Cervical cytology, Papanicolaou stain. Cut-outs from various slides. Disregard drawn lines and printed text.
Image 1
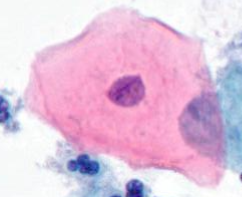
The finding here is superficial squamous cell(s).
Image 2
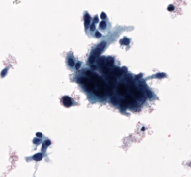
Read as squamous cell carcinoma.
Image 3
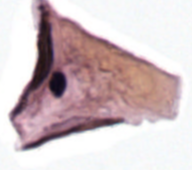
The finding here is superficial squamous cell(s).
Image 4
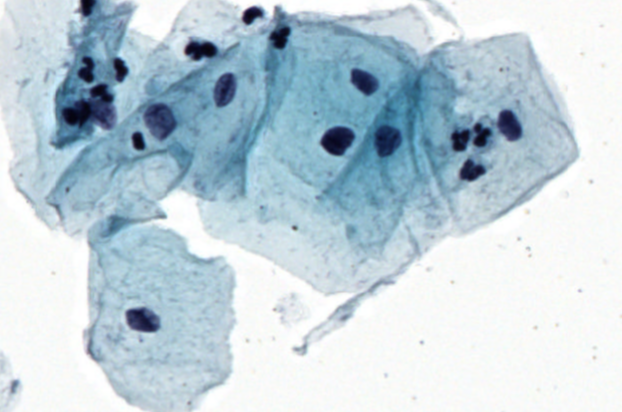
This shows intermediate squamous cell(s).
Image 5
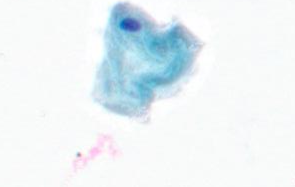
Superficial squamous cell(s).
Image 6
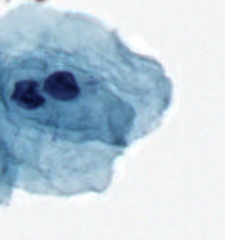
Read as intermediate squamous cell(s).
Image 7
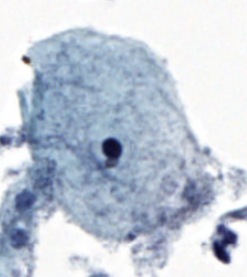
Interpretation: superficial squamous cell(s).
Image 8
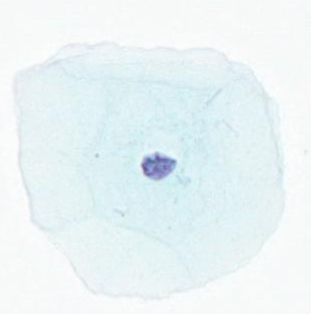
The finding here is intermediate squamous cell(s).